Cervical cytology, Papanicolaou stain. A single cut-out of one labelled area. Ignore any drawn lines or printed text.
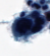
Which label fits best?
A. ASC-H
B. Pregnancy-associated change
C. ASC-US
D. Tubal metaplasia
A. ASC-H